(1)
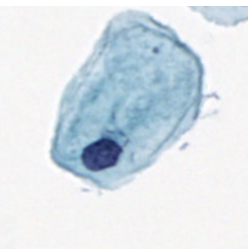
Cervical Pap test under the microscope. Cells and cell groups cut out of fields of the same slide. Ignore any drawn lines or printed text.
Read as intermediate squamous cell(s).
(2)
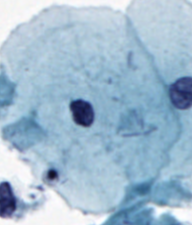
Superficial squamous cell(s).
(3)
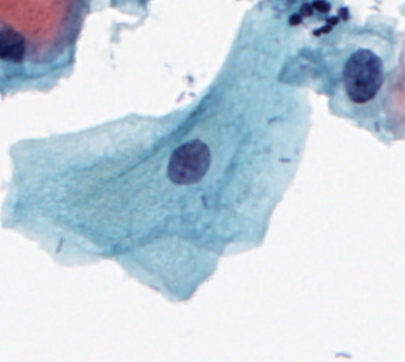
Intermediate squamous cell(s).